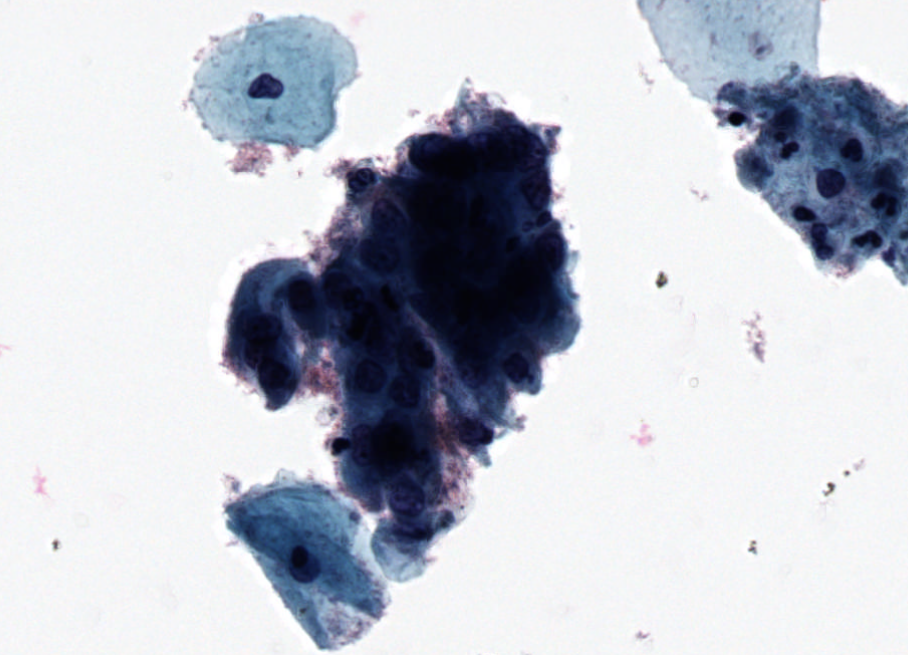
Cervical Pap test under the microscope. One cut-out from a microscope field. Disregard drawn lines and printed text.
Seen here: endocervical glandular cell(s) (category: normal cellular component).